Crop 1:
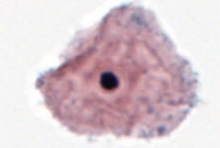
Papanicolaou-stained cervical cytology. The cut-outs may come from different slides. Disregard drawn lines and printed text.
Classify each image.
Interpretation: superficial squamous cell(s).
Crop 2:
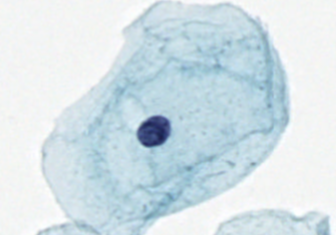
Read as intermediate squamous cell(s).
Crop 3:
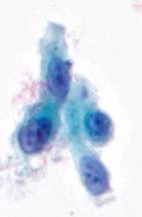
Interpretation: high-grade squamous intraepithelial lesion (HSIL).
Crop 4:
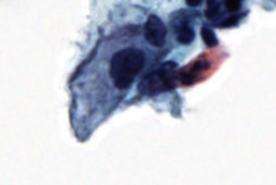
LSIL.
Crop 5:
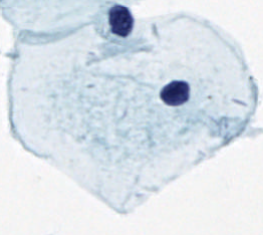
Superficial squamous cell(s).